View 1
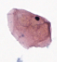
Cervical Pap test under the microscope.
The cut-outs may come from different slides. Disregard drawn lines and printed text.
{"finding": "superficial squamous cell(s)", "category": "normal cellular component"}
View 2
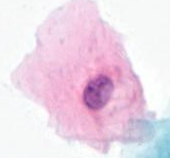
{"finding": "keratotic change", "category": "non-neoplastic finding"}
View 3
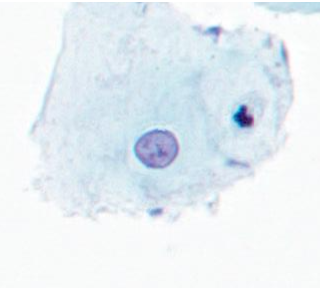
{"finding": "intermediate squamous cell(s)", "category": "normal cellular component"}
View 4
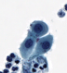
{"finding": "squamous metaplasia", "category": "non-neoplastic finding"}
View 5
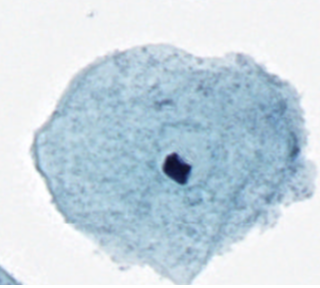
{"finding": "superficial squamous cell(s)", "category": "normal cellular component"}
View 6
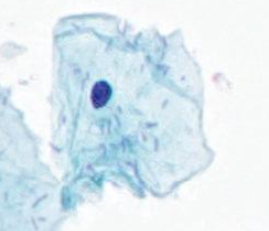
{"finding": "intermediate squamous cell(s)", "category": "normal cellular component"}